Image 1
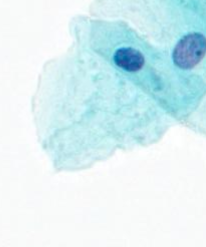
Cervical Pap test under the microscope.
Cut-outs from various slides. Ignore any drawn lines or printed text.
Intermediate squamous cell(s). Category: normal cellular component.
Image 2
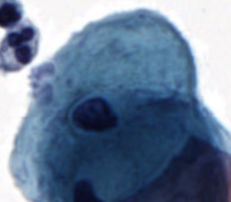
The finding here is intermediate squamous cell(s).
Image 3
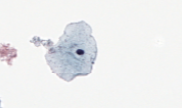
Read as intermediate squamous cell(s).
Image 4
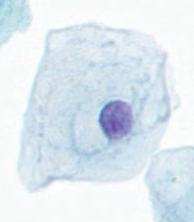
Interpretation: intermediate squamous cell(s).
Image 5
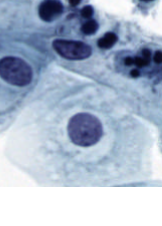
Read as intermediate squamous cell(s).
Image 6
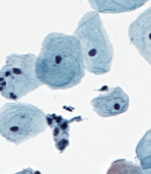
Interpretation: intermediate squamous cell(s).